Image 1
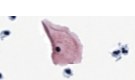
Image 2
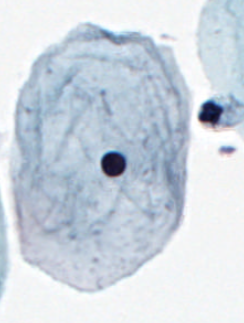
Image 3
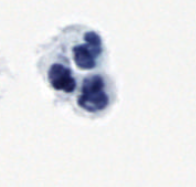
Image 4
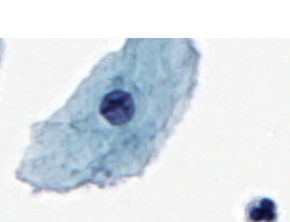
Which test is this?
Gynecologic cytology (Pap test).
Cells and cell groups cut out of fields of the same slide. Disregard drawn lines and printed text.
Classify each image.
Image 1: superficial squamous cell(s)
Image 2: superficial squamous cell(s)
Image 3: neutrophil(s)
Image 4: intermediate squamous cell(s)